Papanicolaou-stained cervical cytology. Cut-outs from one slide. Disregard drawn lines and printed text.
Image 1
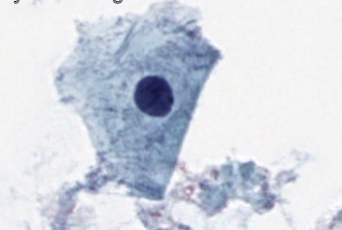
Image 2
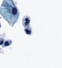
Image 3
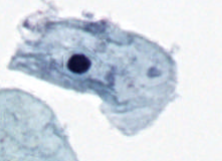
Image 1: intermediate squamous cell(s)
Image 2: neutrophil(s)
Image 3: intermediate squamous cell(s)